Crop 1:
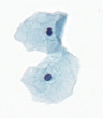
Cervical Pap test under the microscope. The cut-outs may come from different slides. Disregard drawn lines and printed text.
The finding here is superficial squamous cell(s).
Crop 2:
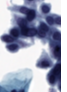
Squamous metaplasia.
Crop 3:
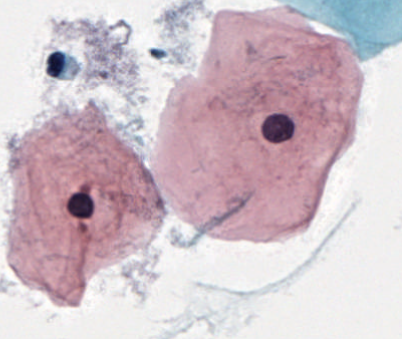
Superficial squamous cell(s).
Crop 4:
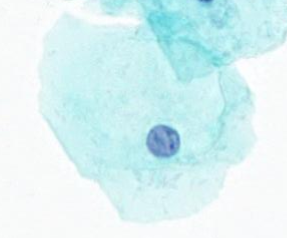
Read as intermediate squamous cell(s).
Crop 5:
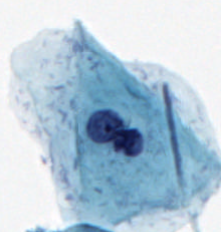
The finding here is intermediate squamous cell(s).